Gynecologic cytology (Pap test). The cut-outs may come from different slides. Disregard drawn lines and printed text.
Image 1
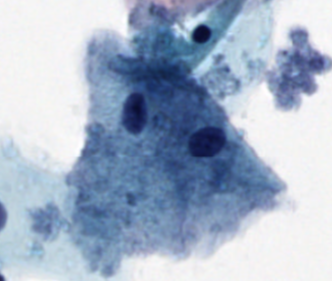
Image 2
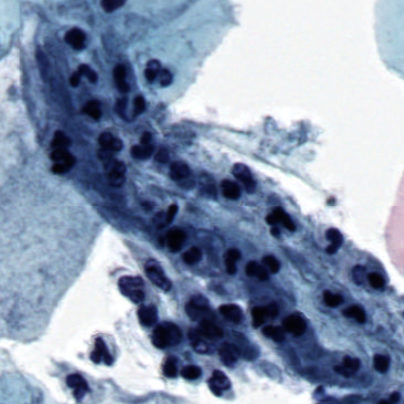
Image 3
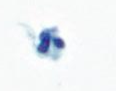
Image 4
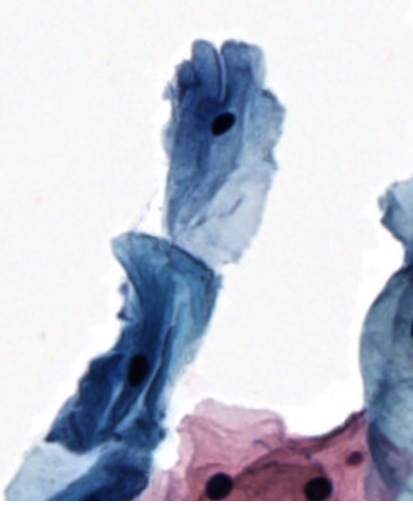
Image 1: Gardnerella vaginalis (shift in flora suggestive of bacterial vaginosis)
Image 2: neutrophil(s)
Image 3: neutrophil(s)
Image 4: superficial squamous cell(s)